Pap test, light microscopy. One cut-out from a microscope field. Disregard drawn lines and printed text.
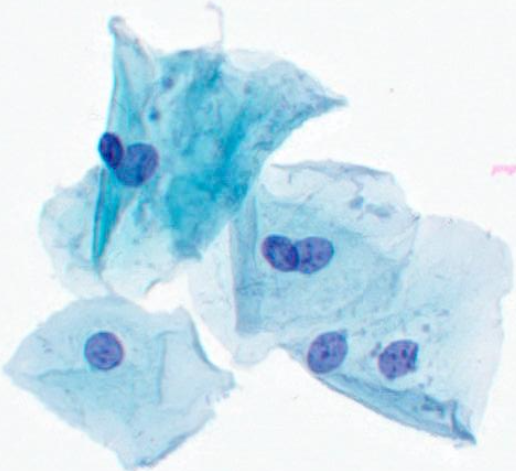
Finding: intermediate squamous cell(s)
Category: normal cellular component